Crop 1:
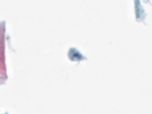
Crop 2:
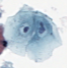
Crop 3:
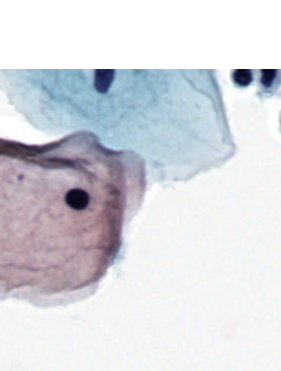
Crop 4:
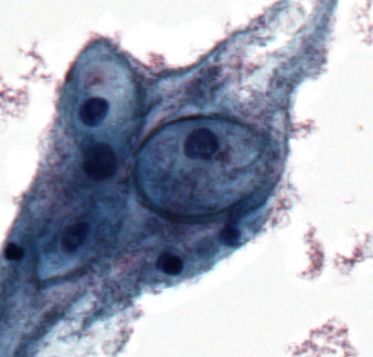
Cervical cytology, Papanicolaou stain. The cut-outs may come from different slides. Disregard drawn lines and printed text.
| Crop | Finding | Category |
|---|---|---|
| 1 | Trichomonas vaginalis | organism |
| 2 | squamous cell(s) with a perinuclear halo | - |
| 3 | superficial squamous cell(s) | normal cellular component |
| 4 | intermediate squamous cell(s) | normal cellular component |